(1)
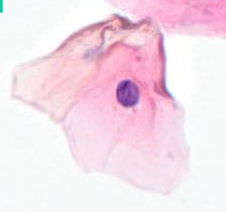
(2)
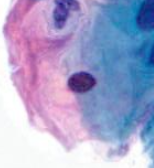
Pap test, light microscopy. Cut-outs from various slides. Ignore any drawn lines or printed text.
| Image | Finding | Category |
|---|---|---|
| 1 | superficial squamous cell(s) | normal cellular component |
| 2 | superficial squamous cell(s) | normal cellular component |